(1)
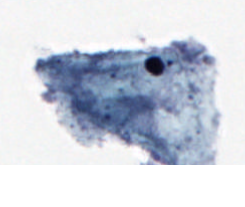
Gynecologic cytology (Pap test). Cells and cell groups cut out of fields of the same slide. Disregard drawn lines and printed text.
Finding: Gardnerella vaginalis
Category: organism
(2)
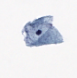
Finding: Gardnerella vaginalis
Category: organism
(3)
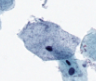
Finding: Gardnerella vaginalis
Category: organism
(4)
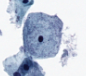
Finding: Gardnerella vaginalis
Category: organism
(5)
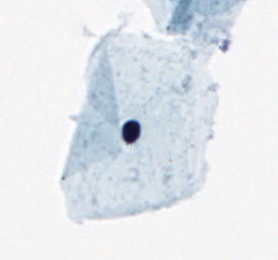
Finding: superficial squamous cell(s)
Category: normal cellular component